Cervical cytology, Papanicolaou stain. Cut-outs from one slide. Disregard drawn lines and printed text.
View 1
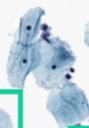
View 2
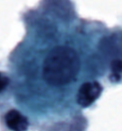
View 1: intermediate squamous cell(s)
View 2: ASC-US